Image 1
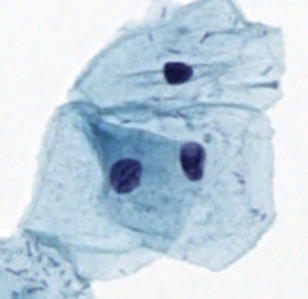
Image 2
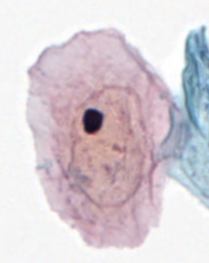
Cervical Pap test under the microscope.
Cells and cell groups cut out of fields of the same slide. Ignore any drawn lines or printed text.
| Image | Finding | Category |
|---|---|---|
| 1 | intermediate squamous cell(s) | normal cellular component |
| 2 | superficial squamous cell(s) | normal cellular component |